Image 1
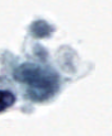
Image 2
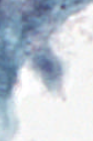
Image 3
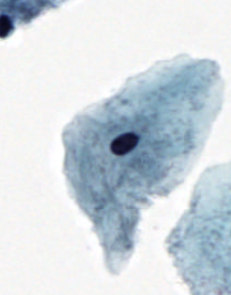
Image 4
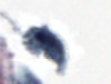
Cervical Pap test under the microscope.
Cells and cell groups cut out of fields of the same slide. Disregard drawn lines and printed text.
Image 1: Trichomonas vaginalis
Image 2: Trichomonas vaginalis
Image 3: superficial squamous cell(s)
Image 4: Trichomonas vaginalis